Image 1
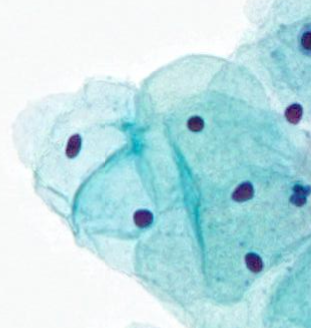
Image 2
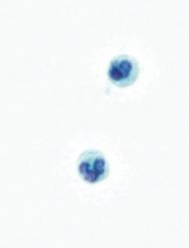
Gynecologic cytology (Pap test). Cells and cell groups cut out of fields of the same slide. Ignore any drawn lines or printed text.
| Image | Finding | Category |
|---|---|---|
| 1 | superficial squamous cell(s) | normal cellular component |
| 2 | neutrophil(s) | - |